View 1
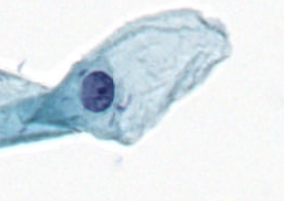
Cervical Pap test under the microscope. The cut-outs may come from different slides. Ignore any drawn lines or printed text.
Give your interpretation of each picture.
This shows intermediate squamous cell(s).
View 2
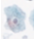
Interpretation: squamous cell(s) with a perinuclear halo.
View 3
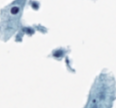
Interpretation: Trichomonas vaginalis.
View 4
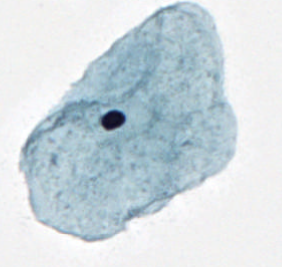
Superficial squamous cell(s). Category: normal cellular component.